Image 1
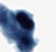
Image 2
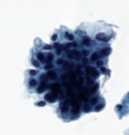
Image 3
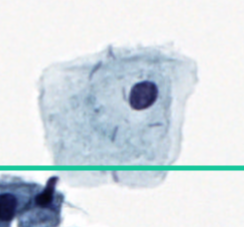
Cervical cytology, Papanicolaou stain.
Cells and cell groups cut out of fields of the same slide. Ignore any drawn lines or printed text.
Image 1: ASC-H
Image 2: HSIL
Image 3: intermediate squamous cell(s)